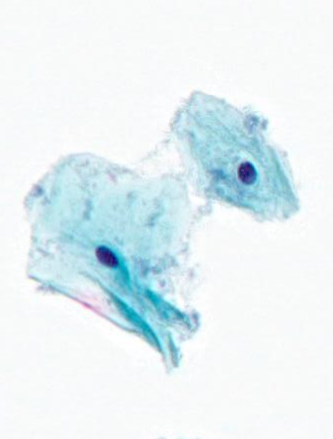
Cervical Pap test under the microscope.
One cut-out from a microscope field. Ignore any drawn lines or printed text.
{"finding": "superficial squamous cell(s)", "category": "normal cellular component"}